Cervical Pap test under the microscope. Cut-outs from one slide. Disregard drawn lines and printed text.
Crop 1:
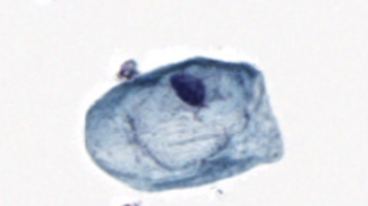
Intermediate squamous cell(s).
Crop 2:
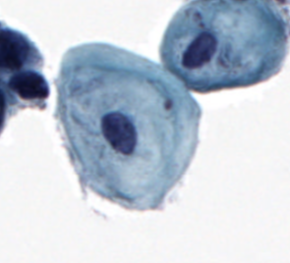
Read as squamous metaplasia.
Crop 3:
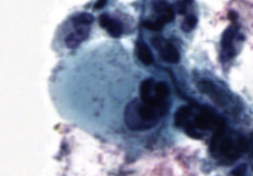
This shows squamous metaplasia.
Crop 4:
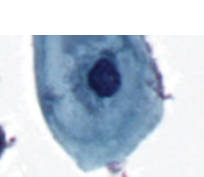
The finding here is squamous metaplasia.
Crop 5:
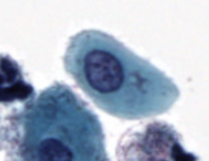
Seen here: squamous metaplasia (category: non-neoplastic finding).
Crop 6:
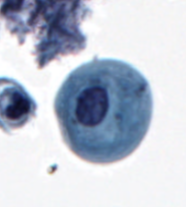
Squamous metaplasia. Category: non-neoplastic finding.